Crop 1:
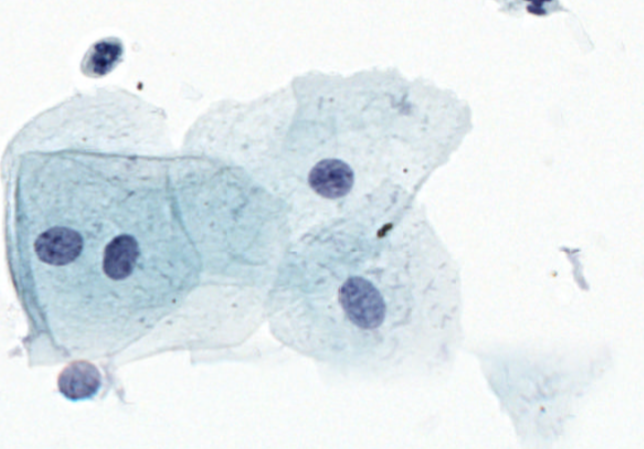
Cervical cytology, Papanicolaou stain.
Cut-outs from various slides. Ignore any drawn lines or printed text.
{"finding": "intermediate squamous cell(s)", "category": "normal cellular component"}
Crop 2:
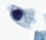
{"finding": "ASC-H", "category": "epithelial cell abnormality, squamous"}
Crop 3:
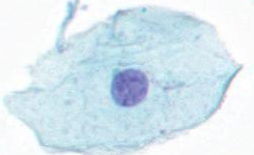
{"finding": "intermediate squamous cell(s)", "category": "normal cellular component"}